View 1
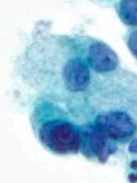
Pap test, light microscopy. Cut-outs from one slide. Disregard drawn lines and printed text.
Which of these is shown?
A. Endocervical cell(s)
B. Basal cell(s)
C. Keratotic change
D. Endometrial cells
A. Endocervical cell(s)
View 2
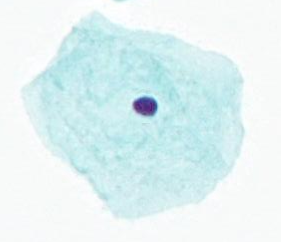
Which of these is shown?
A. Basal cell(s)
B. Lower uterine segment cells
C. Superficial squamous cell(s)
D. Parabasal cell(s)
C. Superficial squamous cell(s)